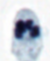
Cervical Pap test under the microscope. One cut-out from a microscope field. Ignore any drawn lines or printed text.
This shows polymorphonuclear neutrophil(s).